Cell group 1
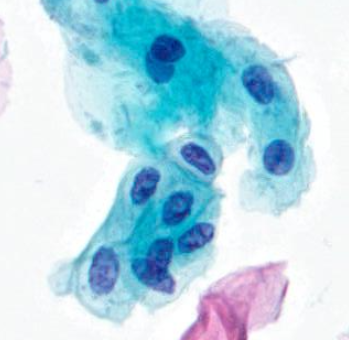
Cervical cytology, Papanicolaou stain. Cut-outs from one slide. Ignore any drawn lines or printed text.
Finding: ASC-US
Category: epithelial cell abnormality, squamous
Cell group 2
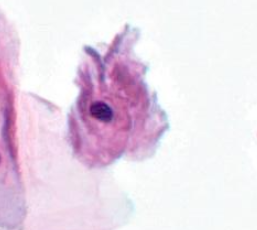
Finding: superficial squamous cell(s)
Category: normal cellular component
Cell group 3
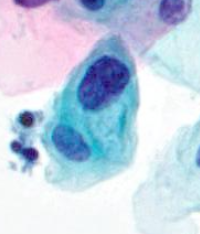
Finding: LSIL
Category: epithelial cell abnormality, squamous